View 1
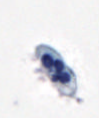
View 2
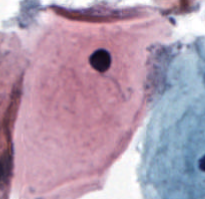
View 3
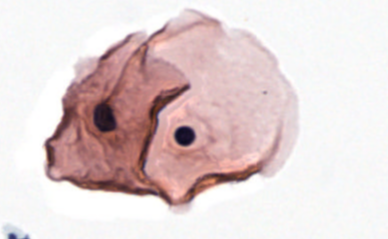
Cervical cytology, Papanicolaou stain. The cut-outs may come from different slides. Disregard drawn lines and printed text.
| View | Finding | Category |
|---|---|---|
| 1 | polymorphonuclear neutrophil(s) | - |
| 2 | superficial squamous cell(s) | normal cellular component |
| 3 | superficial squamous cell(s) | normal cellular component |